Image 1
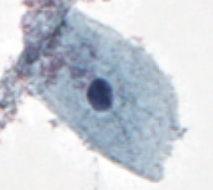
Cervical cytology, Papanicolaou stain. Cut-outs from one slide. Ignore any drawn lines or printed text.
Read as intermediate squamous cell(s).
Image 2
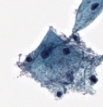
This shows Gardnerella vaginalis.
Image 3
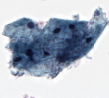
The finding here is Gardnerella vaginalis.
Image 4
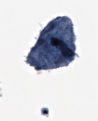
Gardnerella vaginalis. Category: organism.
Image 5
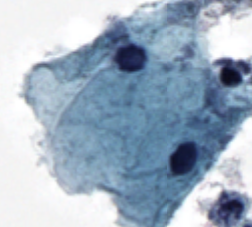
Read as superficial squamous cell(s).